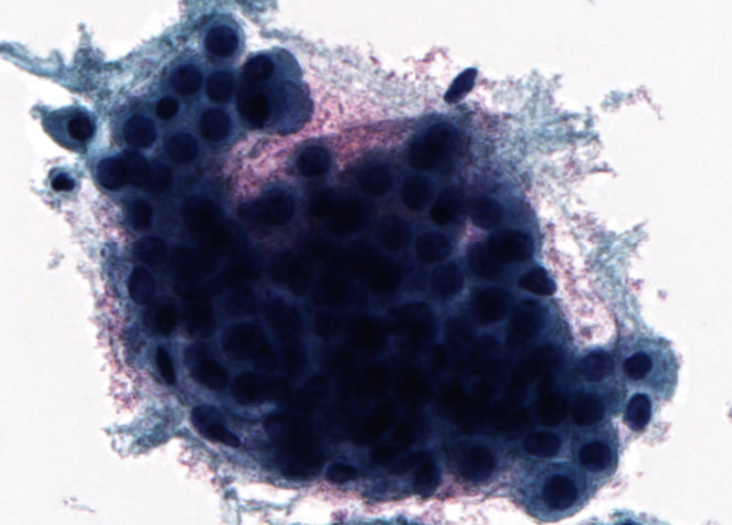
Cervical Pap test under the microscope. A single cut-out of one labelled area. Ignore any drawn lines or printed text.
Seen here: endocervical cell(s) (category: normal cellular component).